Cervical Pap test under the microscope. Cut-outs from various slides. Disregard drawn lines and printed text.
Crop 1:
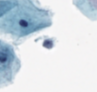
Seen here: Trichomonas vaginalis (category: organism).
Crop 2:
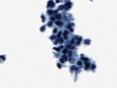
Neutrophil(s).